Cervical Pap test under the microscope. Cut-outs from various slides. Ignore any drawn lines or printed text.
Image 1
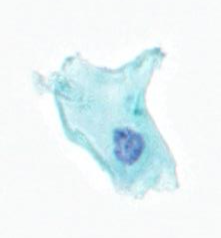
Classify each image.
Read as intermediate squamous cell(s).
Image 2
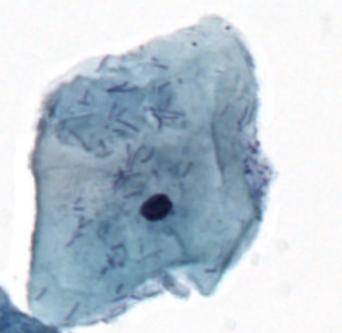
Seen here: superficial squamous cell(s) (category: normal cellular component).
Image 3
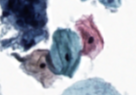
Superficial squamous cell(s). Category: normal cellular component.